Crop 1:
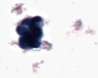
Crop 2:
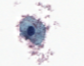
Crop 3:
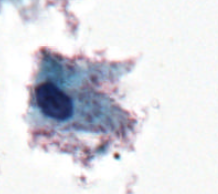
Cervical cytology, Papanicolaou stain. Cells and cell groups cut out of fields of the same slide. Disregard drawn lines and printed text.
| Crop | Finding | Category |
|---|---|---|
| 1 | endocervical adenocarcinoma | epithelial cell abnormality, glandular |
| 2 | squamous metaplasia | non-neoplastic finding |
| 3 | intermediate squamous cell(s) | normal cellular component |